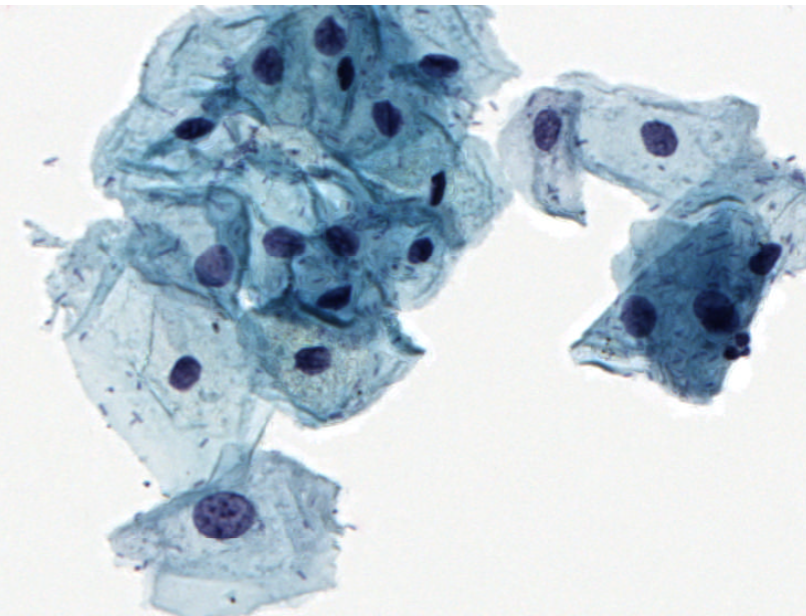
Papanicolaou-stained cervical cytology.
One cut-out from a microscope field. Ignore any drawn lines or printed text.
{"finding": "intermediate squamous cell(s)", "category": "normal cellular component"}